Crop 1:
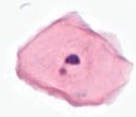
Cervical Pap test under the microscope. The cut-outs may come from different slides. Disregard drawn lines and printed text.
Superficial squamous cell(s). Category: normal cellular component.
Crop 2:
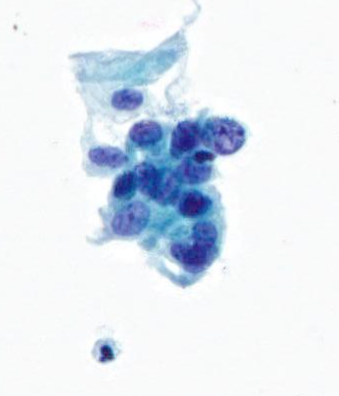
HSIL.